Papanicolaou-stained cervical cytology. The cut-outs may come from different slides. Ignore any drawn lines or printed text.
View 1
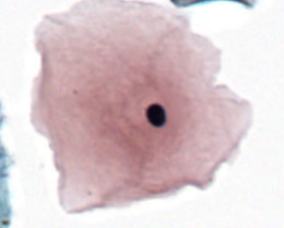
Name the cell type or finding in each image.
Superficial squamous cell(s). Category: normal cellular component.
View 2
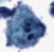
Interpretation: Gardnerella vaginalis (shift in flora suggestive of bacterial vaginosis).
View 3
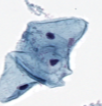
Intermediate squamous cell(s).
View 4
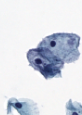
Read as Gardnerella vaginalis (shift in flora suggestive of bacterial vaginosis).
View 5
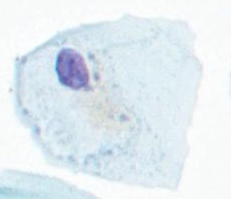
Interpretation: intermediate squamous cell(s).